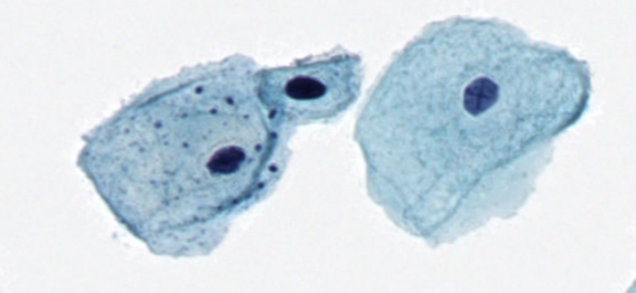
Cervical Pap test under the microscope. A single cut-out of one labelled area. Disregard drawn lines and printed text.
Finding: intermediate squamous cell(s)
Category: normal cellular component